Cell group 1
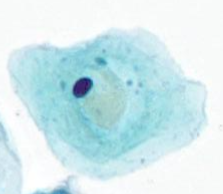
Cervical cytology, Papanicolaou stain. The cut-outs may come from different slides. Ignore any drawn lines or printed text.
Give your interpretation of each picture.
Superficial squamous cell(s).
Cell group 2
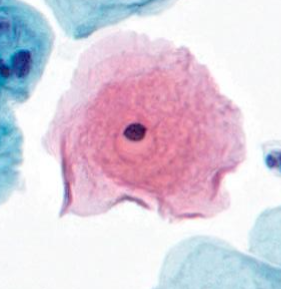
Superficial squamous cell(s).